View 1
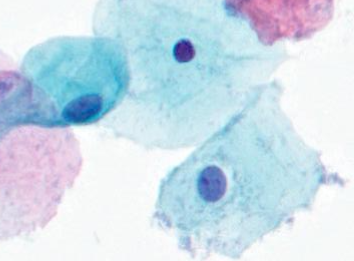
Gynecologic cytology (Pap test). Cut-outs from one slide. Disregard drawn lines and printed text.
Finding: intermediate squamous cell(s)
Category: normal cellular component
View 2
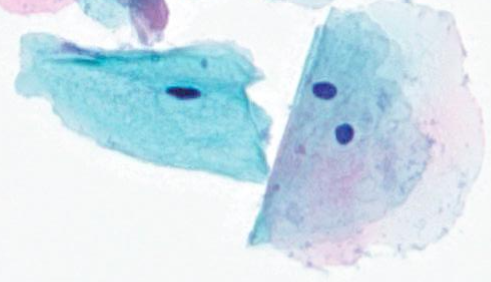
Finding: superficial squamous cell(s)
Category: normal cellular component
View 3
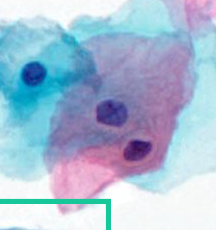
Finding: superficial squamous cell(s)
Category: normal cellular component
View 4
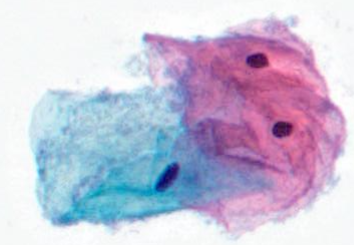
Finding: superficial squamous cell(s)
Category: normal cellular component
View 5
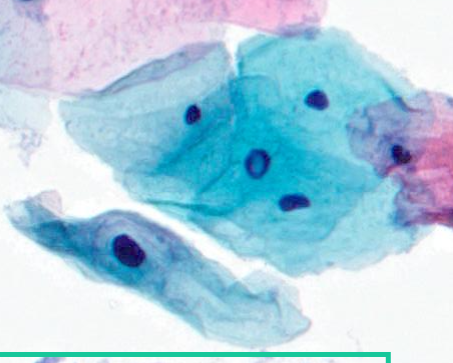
Finding: intermediate squamous cell(s)
Category: normal cellular component
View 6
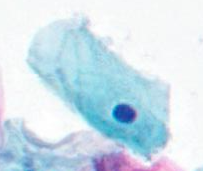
Finding: superficial squamous cell(s)
Category: normal cellular component
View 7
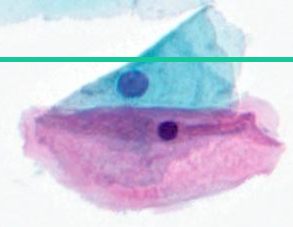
Finding: superficial squamous cell(s)
Category: normal cellular component
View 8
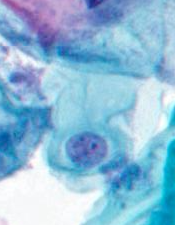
Finding: intermediate squamous cell(s)
Category: normal cellular component